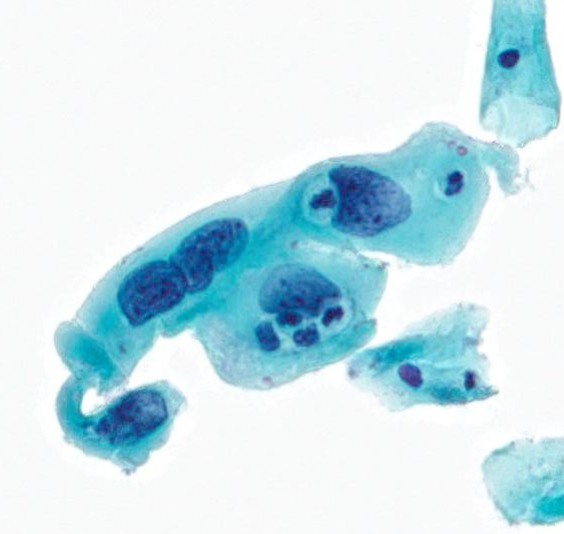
Gynecologic cytology (Pap test).
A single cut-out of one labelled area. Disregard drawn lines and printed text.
Finding: low-grade squamous intraepithelial lesion (LSIL)
Category: epithelial cell abnormality, squamous